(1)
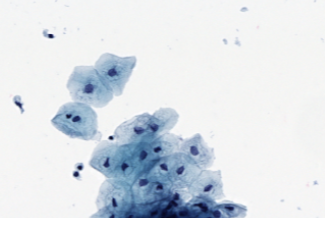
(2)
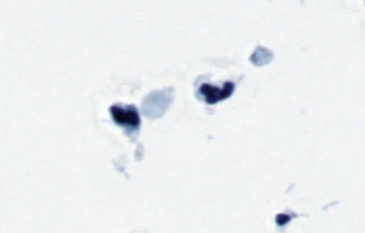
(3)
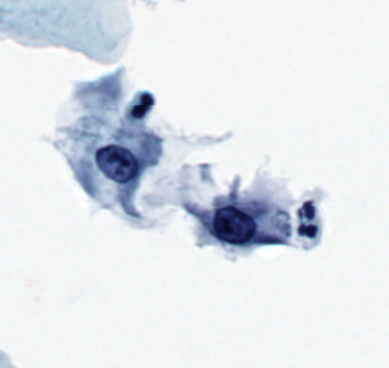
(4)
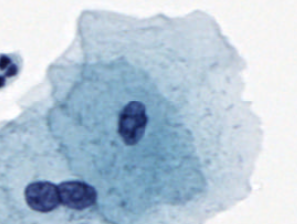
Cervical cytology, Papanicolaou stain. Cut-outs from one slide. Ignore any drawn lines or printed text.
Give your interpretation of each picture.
Image 1: intermediate squamous cell(s)
Image 2: polymorphonuclear neutrophil(s)
Image 3: endocervical cells with repair
Image 4: intermediate squamous cell(s)